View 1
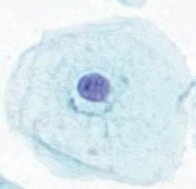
Cervical Pap test under the microscope.
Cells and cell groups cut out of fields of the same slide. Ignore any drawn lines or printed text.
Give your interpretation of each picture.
This shows intermediate squamous cell(s).
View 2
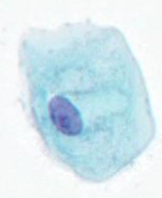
Intermediate squamous cell(s). Category: normal cellular component.
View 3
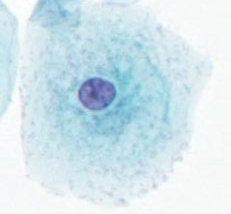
Intermediate squamous cell(s). Category: normal cellular component.
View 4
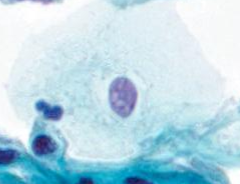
Interpretation: intermediate squamous cell(s).
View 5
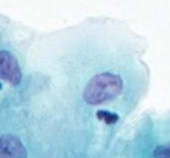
This shows intermediate squamous cell(s).
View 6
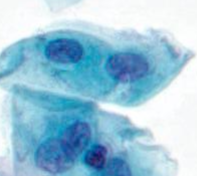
The finding here is intermediate squamous cell(s).
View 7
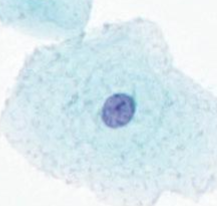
The finding here is intermediate squamous cell(s).
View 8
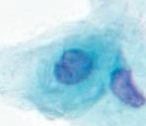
Interpretation: squamous metaplasia.